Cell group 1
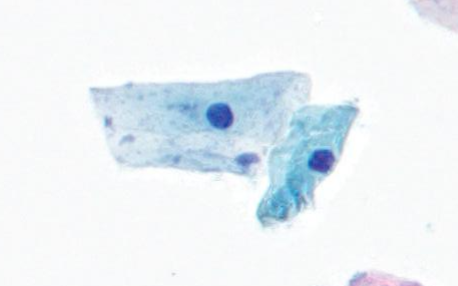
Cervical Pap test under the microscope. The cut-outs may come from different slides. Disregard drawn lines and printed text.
This shows intermediate squamous cell(s).
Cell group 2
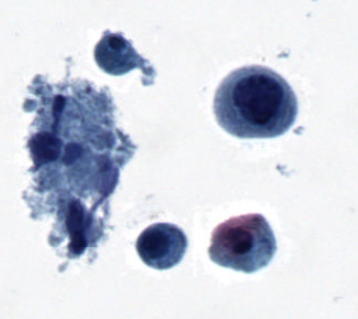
Parabasal cell(s). Category: normal cellular component.
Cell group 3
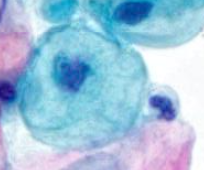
Seen here: intermediate squamous cell(s) (category: normal cellular component).
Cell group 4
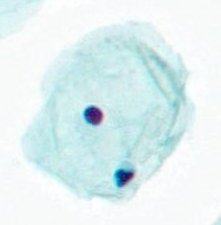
The finding here is superficial squamous cell(s).
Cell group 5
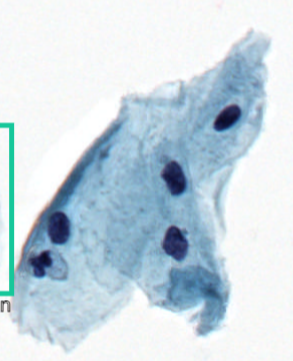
Seen here: intermediate squamous cell(s) (category: normal cellular component).